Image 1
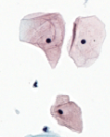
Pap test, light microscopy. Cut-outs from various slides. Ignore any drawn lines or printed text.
{"finding": "superficial squamous cell(s)", "category": "normal cellular component"}
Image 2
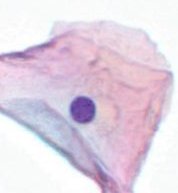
{"finding": "superficial squamous cell(s)", "category": "normal cellular component"}